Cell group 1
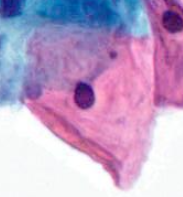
Cervical Pap test under the microscope.
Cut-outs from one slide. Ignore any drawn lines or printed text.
Finding: superficial squamous cell(s)
Category: normal cellular component
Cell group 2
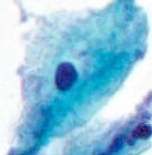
Finding: intermediate squamous cell(s)
Category: normal cellular component
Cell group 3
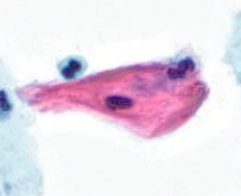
Finding: superficial squamous cell(s)
Category: normal cellular component
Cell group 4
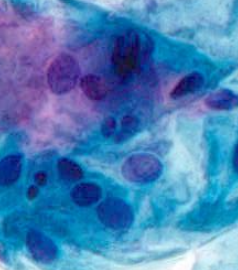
Finding: intermediate squamous cell(s)
Category: normal cellular component